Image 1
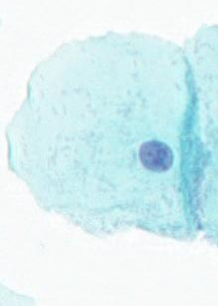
Cervical Pap test under the microscope.
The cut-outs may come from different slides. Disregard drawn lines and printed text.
Finding: intermediate squamous cell(s)
Category: normal cellular component
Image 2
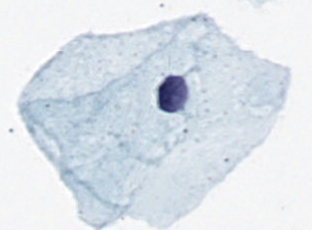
Finding: intermediate squamous cell(s)
Category: normal cellular component
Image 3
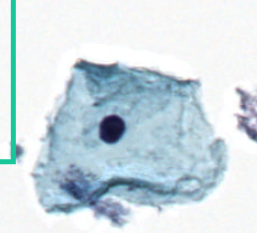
Finding: superficial squamous cell(s)
Category: normal cellular component
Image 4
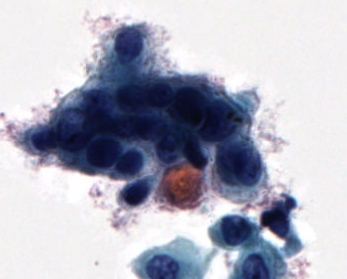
Finding: squamous cell carcinoma (SCC)
Category: epithelial cell abnormality, squamous
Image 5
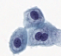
Finding: LSIL
Category: epithelial cell abnormality, squamous